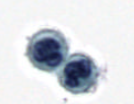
Cervical cytology, Papanicolaou stain.
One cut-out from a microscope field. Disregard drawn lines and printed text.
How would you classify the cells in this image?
Interpretation: polymorphonuclear neutrophil(s).